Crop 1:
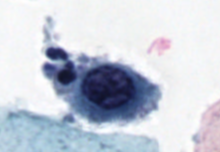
Gynecologic cytology (Pap test).
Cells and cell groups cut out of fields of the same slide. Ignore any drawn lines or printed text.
Squamous metaplasia. Category: non-neoplastic finding.
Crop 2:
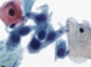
Squamous metaplasia.
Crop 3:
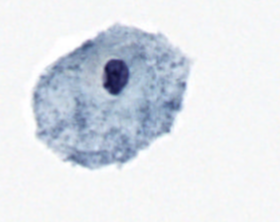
Intermediate squamous cell(s).
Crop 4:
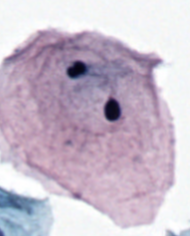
Read as superficial squamous cell(s).
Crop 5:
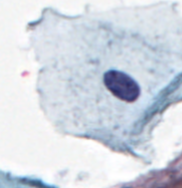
Intermediate squamous cell(s). Category: normal cellular component.